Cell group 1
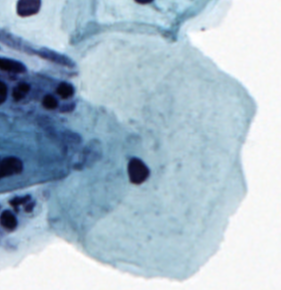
Gynecologic cytology (Pap test).
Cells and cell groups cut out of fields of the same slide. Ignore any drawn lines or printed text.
Finding: superficial squamous cell(s)
Category: normal cellular component
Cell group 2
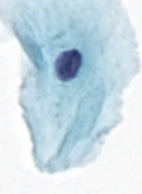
Finding: intermediate squamous cell(s)
Category: normal cellular component
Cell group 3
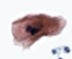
Finding: ASC-US
Category: epithelial cell abnormality, squamous